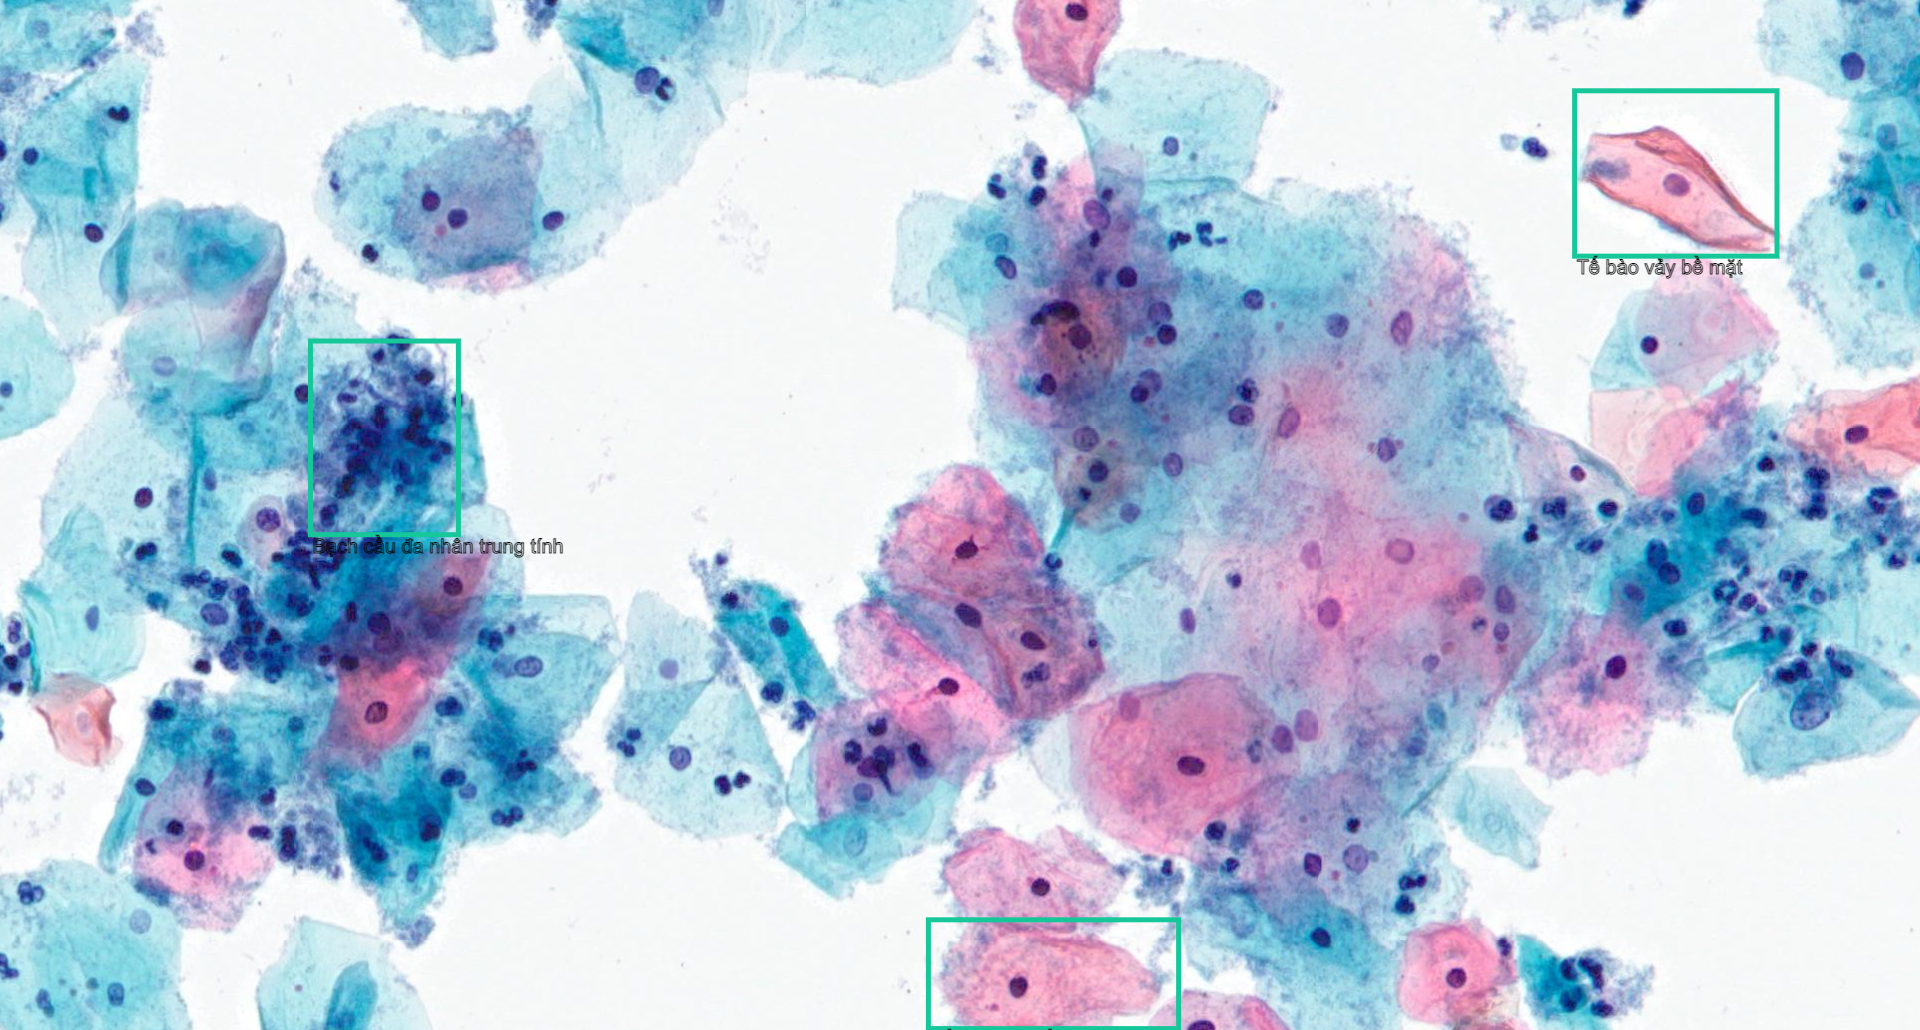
Papanicolaou-stained cervical cytology.
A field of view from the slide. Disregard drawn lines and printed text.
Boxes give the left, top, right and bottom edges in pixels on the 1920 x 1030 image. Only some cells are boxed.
1. Polymorphonuclear neutrophil(s): left=310, top=341, right=458, bottom=535
2. Superficial squamous cell(s): left=928, top=920, right=1179, bottom=1029
3. Superficial squamous cell(s): left=1575, top=91, right=1777, bottom=256